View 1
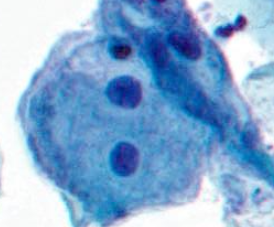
Gynecologic cytology (Pap test).
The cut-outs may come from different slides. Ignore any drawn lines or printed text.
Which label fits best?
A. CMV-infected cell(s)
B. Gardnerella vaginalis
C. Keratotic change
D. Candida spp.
B. Gardnerella vaginalis
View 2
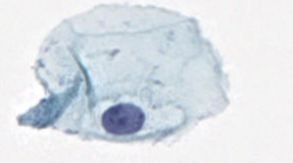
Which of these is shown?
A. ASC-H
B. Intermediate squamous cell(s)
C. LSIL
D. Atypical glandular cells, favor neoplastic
B. Intermediate squamous cell(s)